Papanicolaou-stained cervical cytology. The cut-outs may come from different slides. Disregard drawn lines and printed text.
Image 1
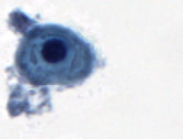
Read as parabasal cell(s).
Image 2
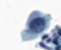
Seen here: atypical squamous cells, cannot exclude HSIL (ASC-H) (category: epithelial cell abnormality, squamous).
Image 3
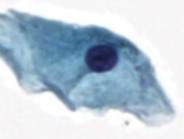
This shows superficial squamous cell(s).
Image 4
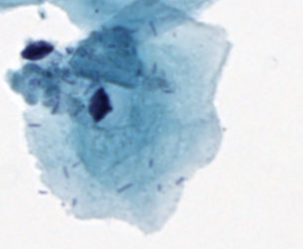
Read as intermediate squamous cell(s).
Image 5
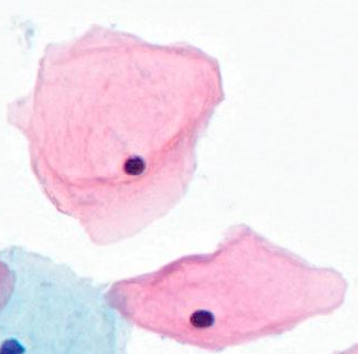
This shows superficial squamous cell(s).
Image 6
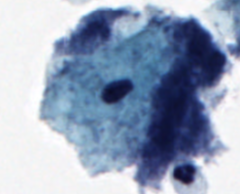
This shows Gardnerella vaginalis (shift in flora suggestive of bacterial vaginosis).